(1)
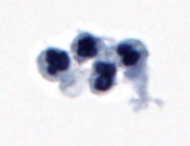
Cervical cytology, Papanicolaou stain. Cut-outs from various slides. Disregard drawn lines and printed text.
Interpretation: neutrophil(s).
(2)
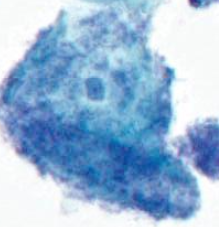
The finding here is Gardnerella vaginalis (shift in flora suggestive of bacterial vaginosis).
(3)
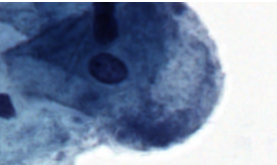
Gardnerella vaginalis (shift in flora suggestive of bacterial vaginosis). Category: organism.
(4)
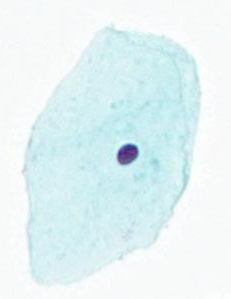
Read as superficial squamous cell(s).
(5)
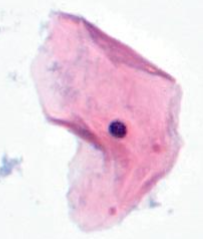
Read as superficial squamous cell(s).
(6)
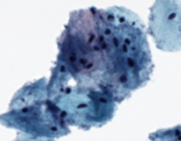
Seen here: Gardnerella vaginalis (shift in flora suggestive of bacterial vaginosis) (category: organism).